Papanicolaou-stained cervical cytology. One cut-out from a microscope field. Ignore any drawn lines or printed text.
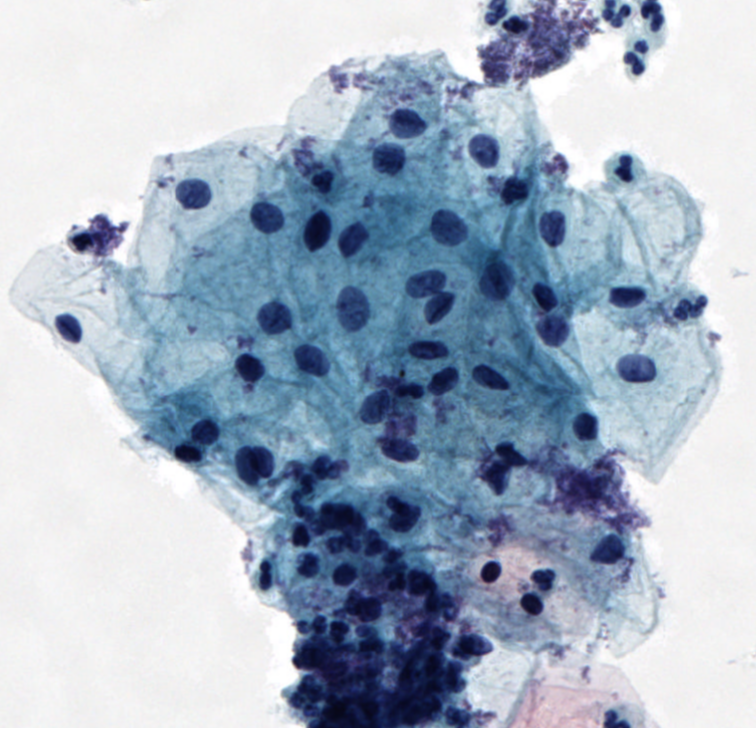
Interpretation: intermediate squamous cell(s).